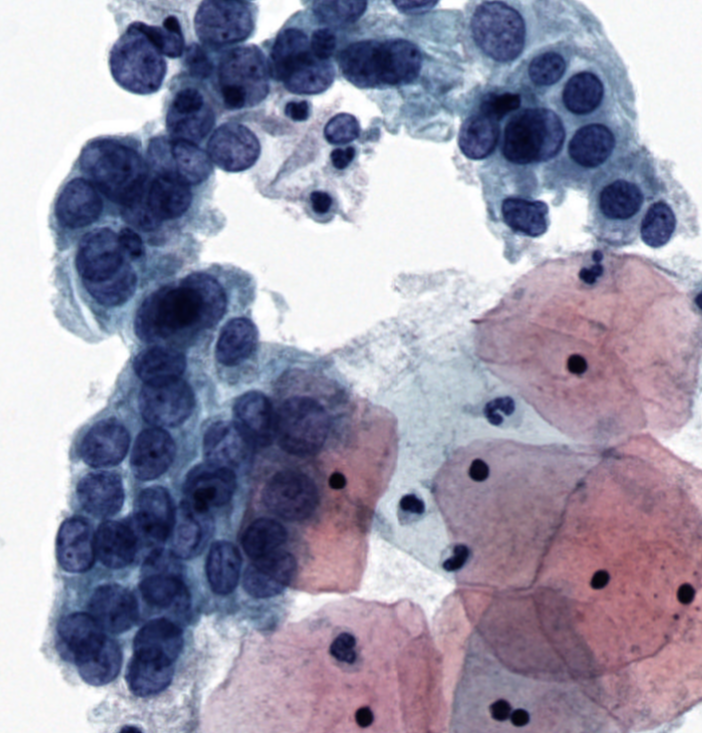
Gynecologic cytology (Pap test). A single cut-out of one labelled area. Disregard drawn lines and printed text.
Seen here: endocervical glandular cell(s) (category: normal cellular component).